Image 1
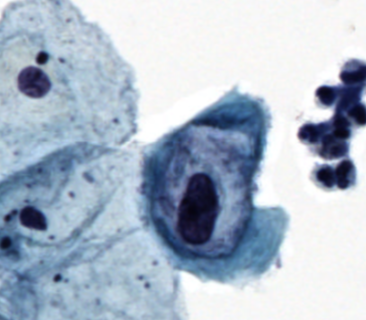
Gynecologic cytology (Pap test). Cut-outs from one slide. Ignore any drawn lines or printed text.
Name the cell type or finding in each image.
Seen here: LSIL (category: epithelial cell abnormality, squamous).
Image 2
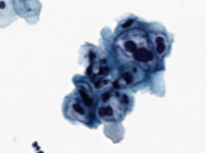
The finding here is LSIL.
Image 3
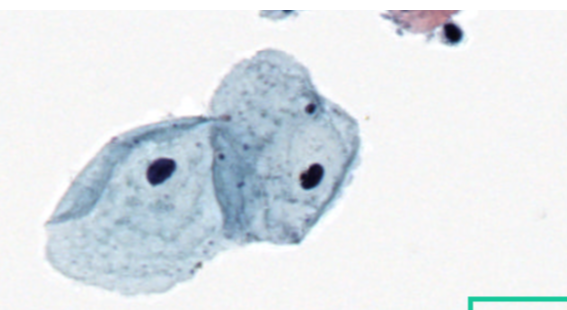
This shows superficial squamous cell(s).
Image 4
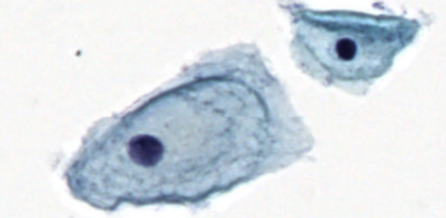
Interpretation: squamous cell(s) with a perinuclear halo.
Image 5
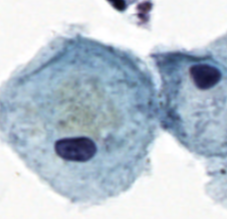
Intermediate squamous cell(s). Category: normal cellular component.